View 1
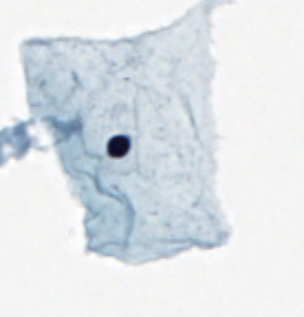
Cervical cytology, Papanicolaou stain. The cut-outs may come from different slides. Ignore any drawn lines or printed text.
The finding here is intermediate squamous cell(s).
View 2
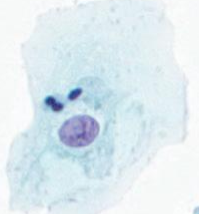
Read as intermediate squamous cell(s).
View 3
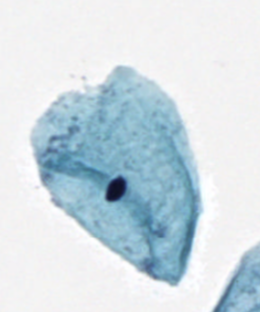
The finding here is superficial squamous cell(s).
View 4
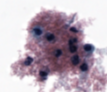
Seen here: shift in flora suggestive of bacterial vaginosis (category: organism).
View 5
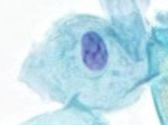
The finding here is intermediate squamous cell(s).
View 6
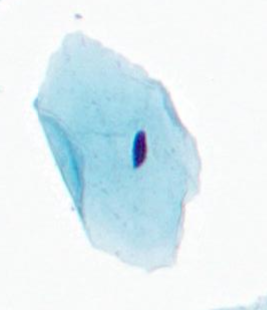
Read as superficial squamous cell(s).